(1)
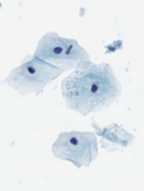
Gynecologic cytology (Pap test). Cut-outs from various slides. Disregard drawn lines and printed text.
Seen here: superficial squamous cell(s) (category: normal cellular component).
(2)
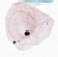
Superficial squamous cell(s). Category: normal cellular component.
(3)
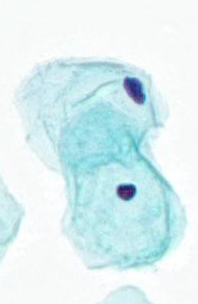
Superficial squamous cell(s). Category: normal cellular component.
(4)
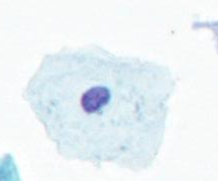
Seen here: intermediate squamous cell(s) (category: normal cellular component).